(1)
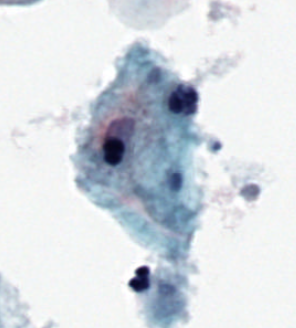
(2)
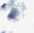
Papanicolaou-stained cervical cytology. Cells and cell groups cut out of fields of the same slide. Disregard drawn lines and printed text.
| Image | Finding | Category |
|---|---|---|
| 1 | superficial squamous cell(s) | normal cellular component |
| 2 | Trichomonas vaginalis | organism |